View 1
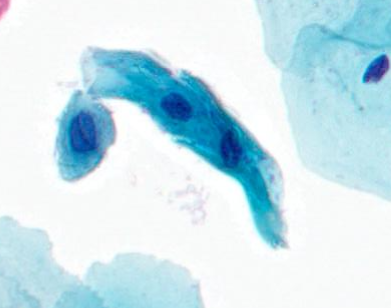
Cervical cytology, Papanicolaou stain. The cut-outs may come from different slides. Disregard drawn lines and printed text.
Finding: squamous metaplasia
Category: non-neoplastic finding
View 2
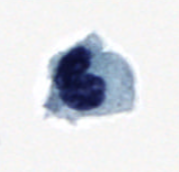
Finding: atypical squamous cells, cannot exclude HSIL (ASC-H)
Category: epithelial cell abnormality, squamous